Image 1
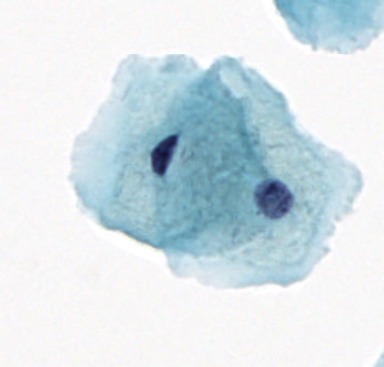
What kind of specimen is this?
Papanicolaou-stained cervical cytology.
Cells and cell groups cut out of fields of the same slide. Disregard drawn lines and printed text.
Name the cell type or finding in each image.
Seen here: intermediate squamous cell(s) (category: normal cellular component).
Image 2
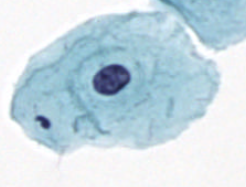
Seen here: intermediate squamous cell(s) (category: normal cellular component).
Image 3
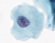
Seen here: atypical squamous cells of undetermined significance (ASC-US) (category: epithelial cell abnormality, squamous).
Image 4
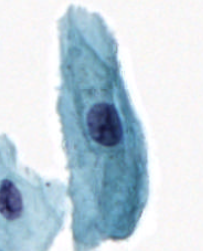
Seen here: intermediate squamous cell(s) (category: normal cellular component).